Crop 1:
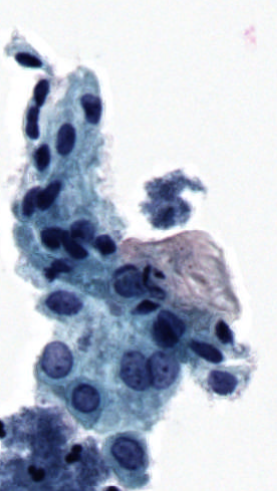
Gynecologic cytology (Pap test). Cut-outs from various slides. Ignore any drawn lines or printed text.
The finding here is high-grade squamous intraepithelial lesion (HSIL).
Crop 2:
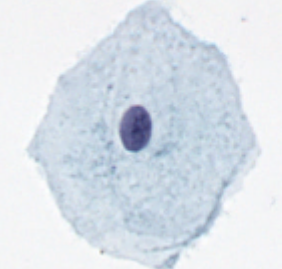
Intermediate squamous cell(s).
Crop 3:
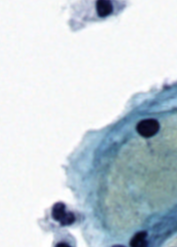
Interpretation: superficial squamous cell(s).
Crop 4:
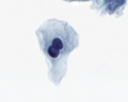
Read as ASC-US.
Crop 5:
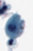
Read as squamous metaplasia.
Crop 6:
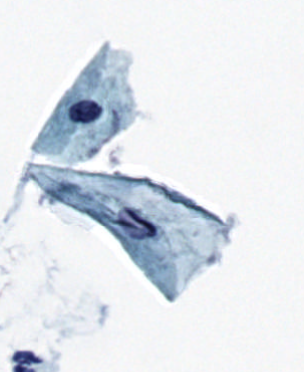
This shows intermediate squamous cell(s).